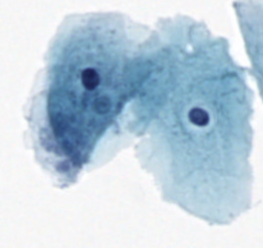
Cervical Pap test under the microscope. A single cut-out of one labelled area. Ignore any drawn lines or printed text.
Finding: intermediate squamous cell(s)
Category: normal cellular component